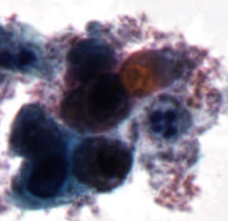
Cervical cytology, Papanicolaou stain.
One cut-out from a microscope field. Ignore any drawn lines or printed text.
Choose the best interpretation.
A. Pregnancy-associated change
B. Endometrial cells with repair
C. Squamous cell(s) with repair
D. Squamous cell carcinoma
D. Squamous cell carcinoma